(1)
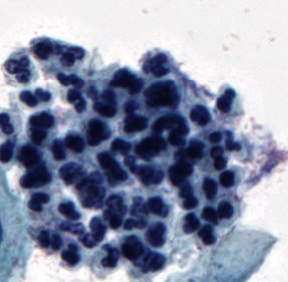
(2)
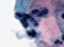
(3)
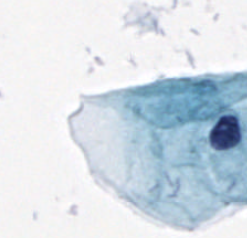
Cervical Pap test under the microscope.
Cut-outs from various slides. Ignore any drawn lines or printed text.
Image 1: neutrophil(s)
Image 2: neutrophil(s)
Image 3: intermediate squamous cell(s)